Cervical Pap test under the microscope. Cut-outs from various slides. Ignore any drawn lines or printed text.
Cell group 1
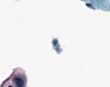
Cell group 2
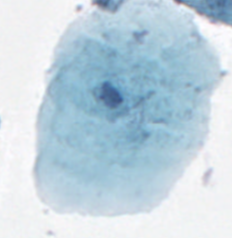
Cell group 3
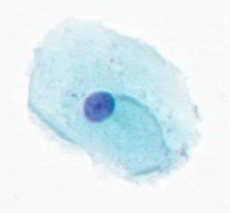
Cell group 1: Trichomonas vaginalis
Cell group 2: superficial squamous cell(s)
Cell group 3: intermediate squamous cell(s)